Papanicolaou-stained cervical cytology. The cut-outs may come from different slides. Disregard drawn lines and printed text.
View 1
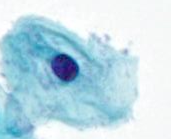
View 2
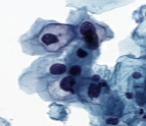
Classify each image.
View 1: ASC-US
View 2: low-grade squamous intraepithelial lesion (LSIL)